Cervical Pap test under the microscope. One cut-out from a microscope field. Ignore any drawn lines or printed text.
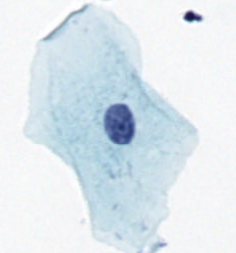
Finding: intermediate squamous cell(s)
Category: normal cellular component